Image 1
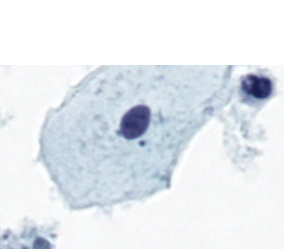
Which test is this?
Cervical cytology, Papanicolaou stain.
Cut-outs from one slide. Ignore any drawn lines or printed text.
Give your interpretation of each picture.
Intermediate squamous cell(s).
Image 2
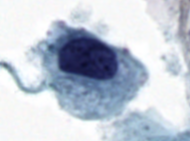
The finding here is ASC-H.
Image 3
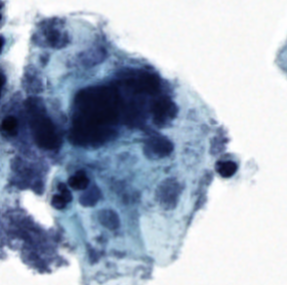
Interpretation: shift in flora suggestive of bacterial vaginosis.
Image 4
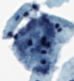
Shift in flora suggestive of bacterial vaginosis. Category: organism.
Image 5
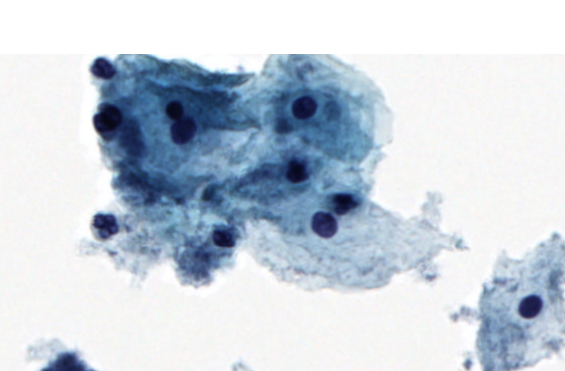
Intermediate squamous cell(s). Category: normal cellular component.